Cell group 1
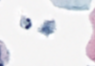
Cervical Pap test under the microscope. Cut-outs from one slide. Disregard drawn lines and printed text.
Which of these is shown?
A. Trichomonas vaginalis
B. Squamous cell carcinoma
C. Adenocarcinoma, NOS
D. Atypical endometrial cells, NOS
A. Trichomonas vaginalis
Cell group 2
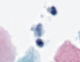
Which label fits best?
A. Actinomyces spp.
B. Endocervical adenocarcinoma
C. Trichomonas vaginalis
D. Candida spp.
C. Trichomonas vaginalis
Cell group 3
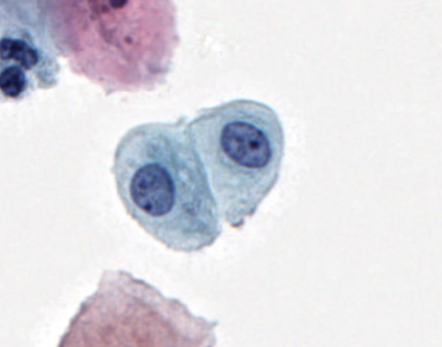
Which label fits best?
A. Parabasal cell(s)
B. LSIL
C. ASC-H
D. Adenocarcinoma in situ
A. Parabasal cell(s)